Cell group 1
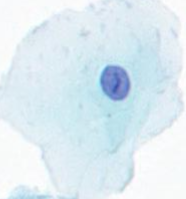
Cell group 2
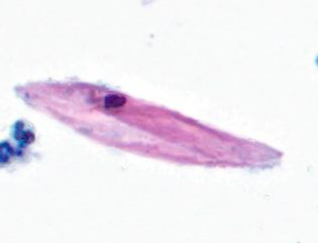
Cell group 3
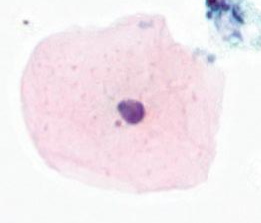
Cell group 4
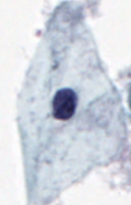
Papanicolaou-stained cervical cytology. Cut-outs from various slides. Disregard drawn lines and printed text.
Cell group 1: intermediate squamous cell(s)
Cell group 2: superficial squamous cell(s)
Cell group 3: superficial squamous cell(s)
Cell group 4: intermediate squamous cell(s)